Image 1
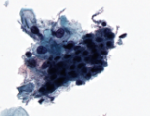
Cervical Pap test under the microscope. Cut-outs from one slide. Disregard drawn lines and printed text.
High-grade squamous intraepithelial lesion (HSIL).
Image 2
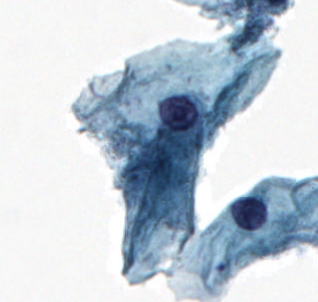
This shows intermediate squamous cell(s).
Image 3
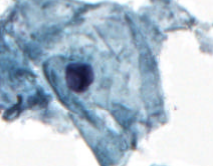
The finding here is intermediate squamous cell(s).
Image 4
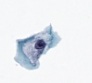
Low-grade squamous intraepithelial lesion (LSIL). Category: epithelial cell abnormality, squamous.
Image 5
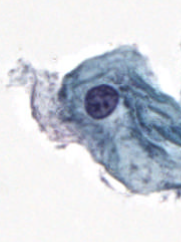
Read as intermediate squamous cell(s).